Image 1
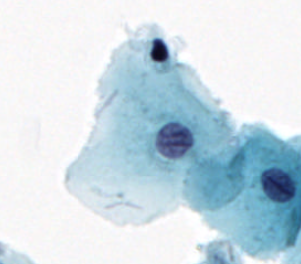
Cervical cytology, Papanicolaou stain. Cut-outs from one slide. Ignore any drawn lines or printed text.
Read as intermediate squamous cell(s).
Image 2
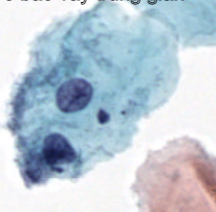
Intermediate squamous cell(s). Category: normal cellular component.